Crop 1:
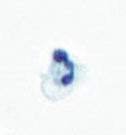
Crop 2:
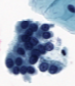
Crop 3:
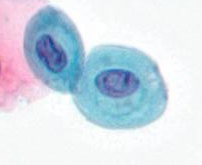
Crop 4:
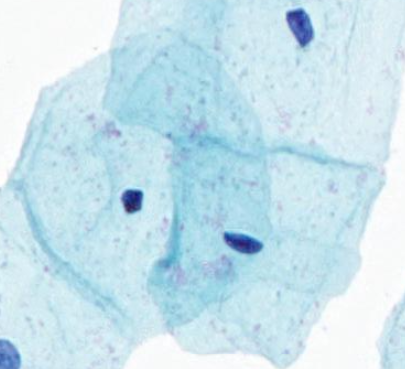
Cervical Pap test under the microscope.
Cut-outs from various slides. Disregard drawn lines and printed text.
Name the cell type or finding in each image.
Crop 1: polymorphonuclear neutrophil(s)
Crop 2: squamous metaplasia
Crop 3: squamous metaplasia
Crop 4: superficial squamous cell(s)